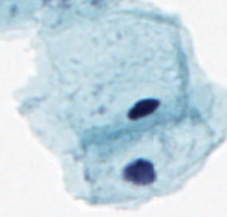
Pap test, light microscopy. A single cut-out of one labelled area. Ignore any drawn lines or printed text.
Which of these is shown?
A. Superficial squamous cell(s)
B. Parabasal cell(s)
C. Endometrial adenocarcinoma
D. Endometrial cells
A. Superficial squamous cell(s)